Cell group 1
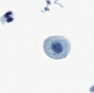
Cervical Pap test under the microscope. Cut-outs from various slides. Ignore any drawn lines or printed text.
Parabasal cell(s).
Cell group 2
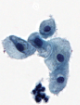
Parabasal cell(s).